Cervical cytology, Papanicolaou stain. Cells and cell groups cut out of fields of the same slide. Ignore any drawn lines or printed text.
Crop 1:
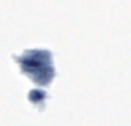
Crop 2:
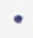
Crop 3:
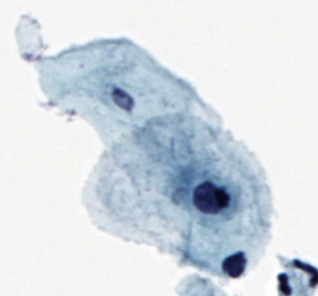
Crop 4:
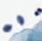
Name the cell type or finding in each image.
Crop 1: Trichomonas vaginalis
Crop 2: Trichomonas vaginalis
Crop 3: intermediate squamous cell(s)
Crop 4: Trichomonas vaginalis